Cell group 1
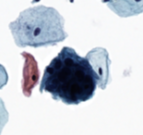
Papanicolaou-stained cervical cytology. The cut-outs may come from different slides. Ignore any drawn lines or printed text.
{"finding": "LSIL", "category": "epithelial cell abnormality, squamous"}
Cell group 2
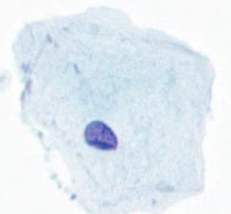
{"finding": "intermediate squamous cell(s)", "category": "normal cellular component"}
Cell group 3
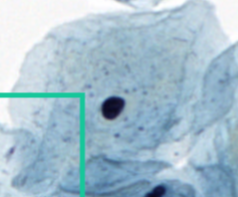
{"finding": "superficial squamous cell(s)", "category": "normal cellular component"}
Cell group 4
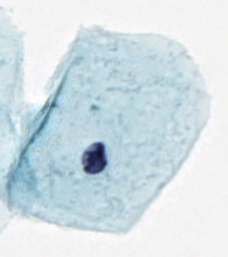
{"finding": "intermediate squamous cell(s)", "category": "normal cellular component"}
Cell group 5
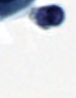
{"finding": "neutrophil(s)"}
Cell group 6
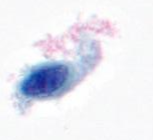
{"finding": "HSIL", "category": "epithelial cell abnormality, squamous"}